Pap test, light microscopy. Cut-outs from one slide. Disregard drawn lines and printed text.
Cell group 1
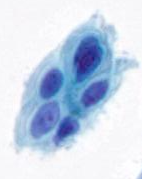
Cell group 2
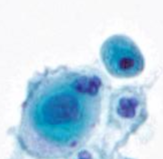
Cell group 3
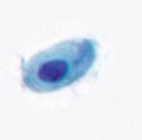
Cell group 1: parabasal cell(s)
Cell group 2: parabasal cell(s)
Cell group 3: parabasal cell(s)